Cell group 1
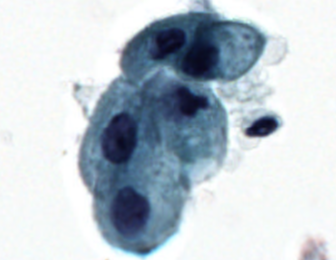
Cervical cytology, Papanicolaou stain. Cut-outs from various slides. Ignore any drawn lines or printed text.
Seen here: intermediate squamous cell(s) (category: normal cellular component).
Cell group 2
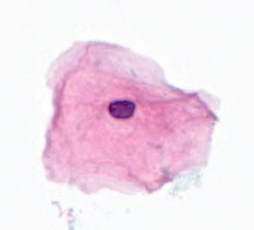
The finding here is superficial squamous cell(s).
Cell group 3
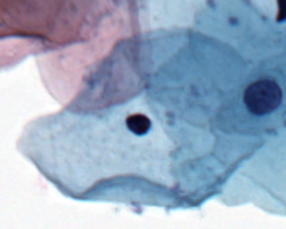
Interpretation: superficial squamous cell(s).
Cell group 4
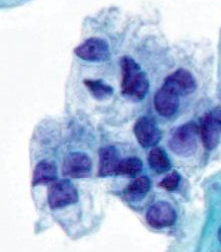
Endocervical glandular cell(s). Category: normal cellular component.
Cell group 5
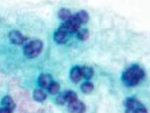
The finding here is neutrophil(s).
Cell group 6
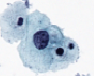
Read as atypical squamous cells of undetermined significance (ASC-US).
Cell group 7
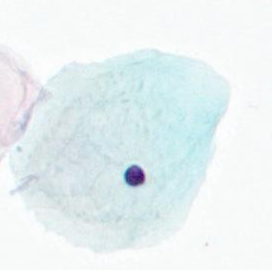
Interpretation: superficial squamous cell(s).
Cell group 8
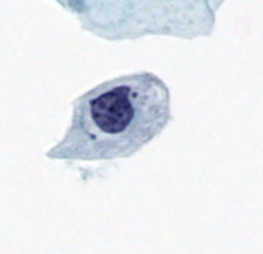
Interpretation: squamous metaplasia.